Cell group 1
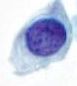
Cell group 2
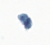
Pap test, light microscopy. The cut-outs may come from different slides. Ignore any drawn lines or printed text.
Cell group 1: ASC-H
Cell group 2: endocervical glandular cell(s)